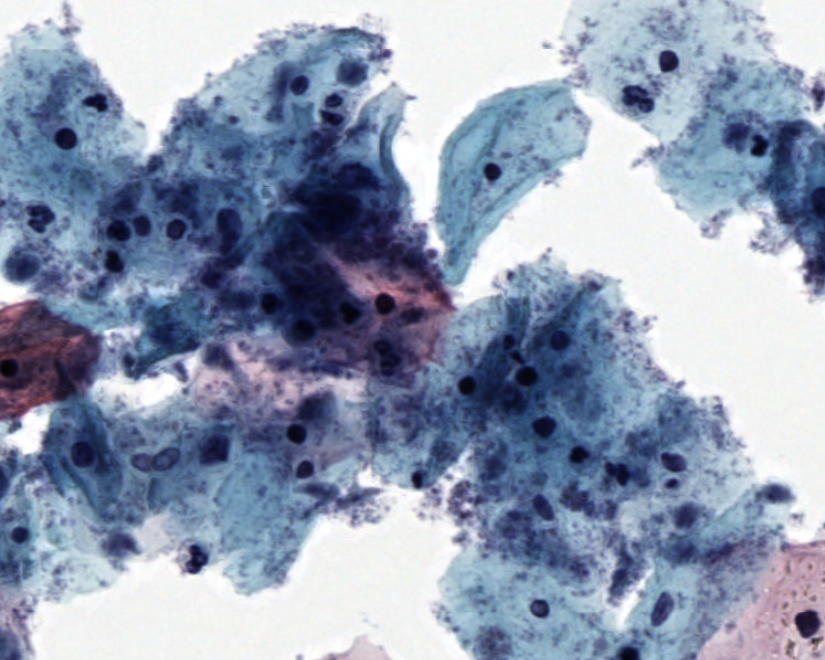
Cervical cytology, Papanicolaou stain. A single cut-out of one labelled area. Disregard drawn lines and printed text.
Finding: shift in flora suggestive of bacterial vaginosis
Category: organism